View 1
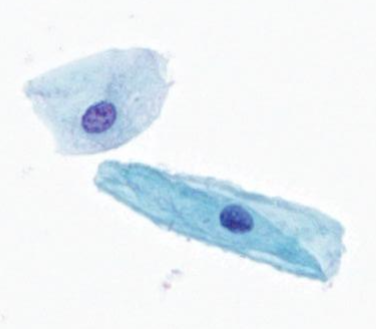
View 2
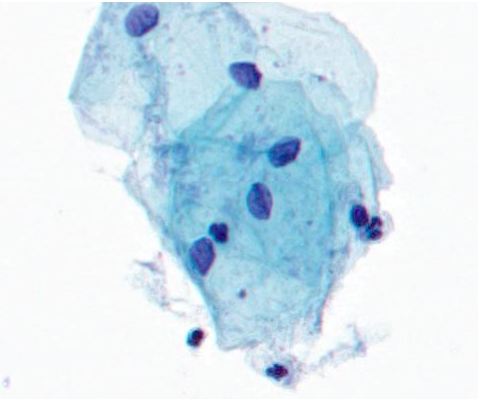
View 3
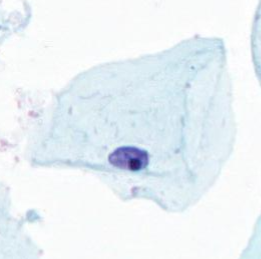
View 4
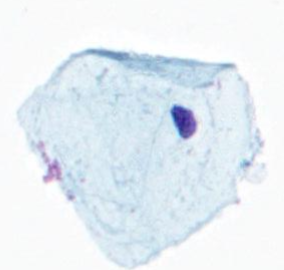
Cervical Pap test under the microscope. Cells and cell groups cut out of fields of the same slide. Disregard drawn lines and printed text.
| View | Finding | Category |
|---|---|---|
| 1 | intermediate squamous cell(s) | normal cellular component |
| 2 | intermediate squamous cell(s) | normal cellular component |
| 3 | intermediate squamous cell(s) | normal cellular component |
| 4 | intermediate squamous cell(s) | normal cellular component |